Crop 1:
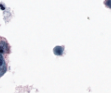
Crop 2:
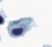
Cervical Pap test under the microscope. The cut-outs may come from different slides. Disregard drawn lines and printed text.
Crop 1: Trichomonas vaginalis
Crop 2: atypical squamous cells, cannot exclude HSIL (ASC-H)